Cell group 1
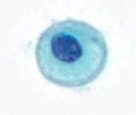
Cervical Pap test under the microscope.
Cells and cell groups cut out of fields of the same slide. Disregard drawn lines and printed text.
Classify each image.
Squamous metaplasia. Category: non-neoplastic finding.
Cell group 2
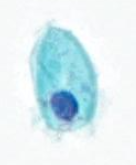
Squamous metaplasia.
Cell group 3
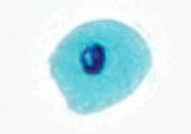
Interpretation: squamous metaplasia.
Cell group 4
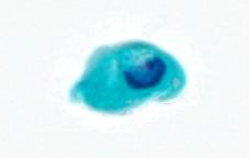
Squamous metaplasia. Category: non-neoplastic finding.
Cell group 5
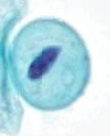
Squamous metaplasia.
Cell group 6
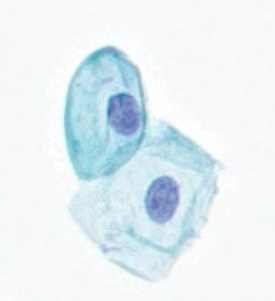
Read as squamous metaplasia.